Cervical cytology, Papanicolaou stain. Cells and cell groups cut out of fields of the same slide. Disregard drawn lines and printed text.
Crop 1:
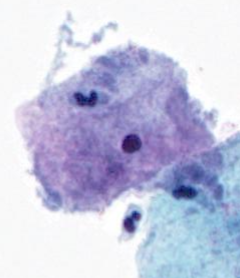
Finding: Gardnerella vaginalis (shift in flora suggestive of bacterial vaginosis)
Category: organism
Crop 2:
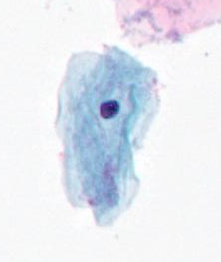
Finding: superficial squamous cell(s)
Category: normal cellular component
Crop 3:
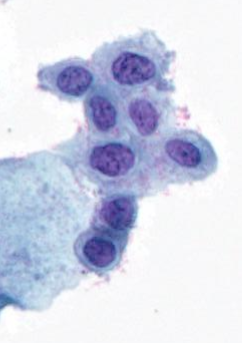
Finding: HSIL
Category: epithelial cell abnormality, squamous
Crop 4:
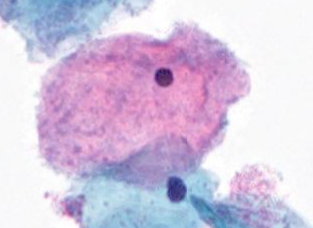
Finding: Gardnerella vaginalis (shift in flora suggestive of bacterial vaginosis)
Category: organism
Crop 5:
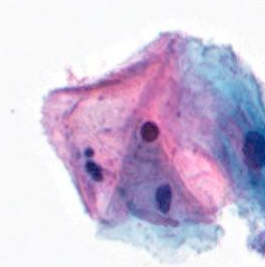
Finding: superficial squamous cell(s)
Category: normal cellular component